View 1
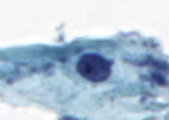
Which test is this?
Cervical Pap test under the microscope.
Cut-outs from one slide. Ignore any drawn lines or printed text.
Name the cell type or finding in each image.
Intermediate squamous cell(s). Category: normal cellular component.
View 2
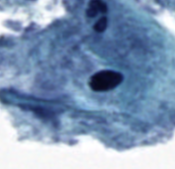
Seen here: Gardnerella vaginalis (shift in flora suggestive of bacterial vaginosis) (category: organism).
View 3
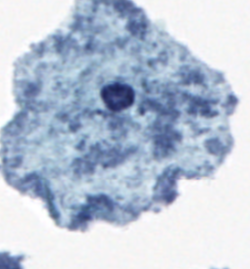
Gardnerella vaginalis (shift in flora suggestive of bacterial vaginosis). Category: organism.
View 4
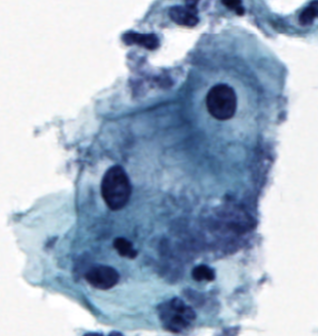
Interpretation: Gardnerella vaginalis (shift in flora suggestive of bacterial vaginosis).